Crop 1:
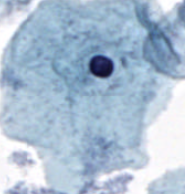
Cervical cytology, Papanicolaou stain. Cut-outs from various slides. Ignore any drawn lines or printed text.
This shows superficial squamous cell(s).
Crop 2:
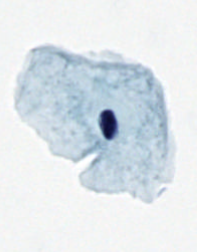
Interpretation: superficial squamous cell(s).